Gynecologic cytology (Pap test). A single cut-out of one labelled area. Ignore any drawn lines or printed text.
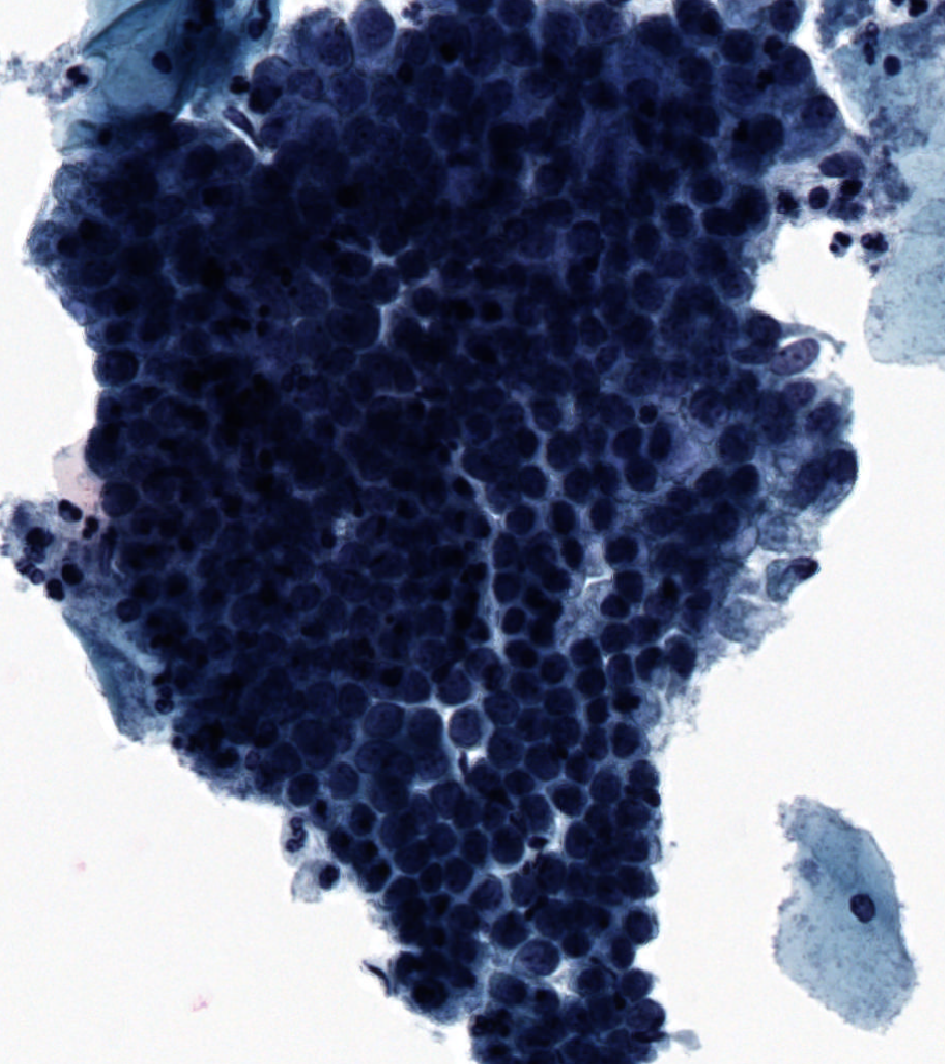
{"finding": "endocervical cell(s)", "category": "normal cellular component"}